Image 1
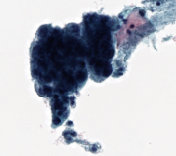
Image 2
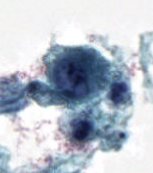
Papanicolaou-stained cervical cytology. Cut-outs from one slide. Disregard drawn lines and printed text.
Image 1: HSIL
Image 2: HSIL